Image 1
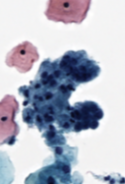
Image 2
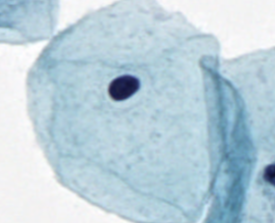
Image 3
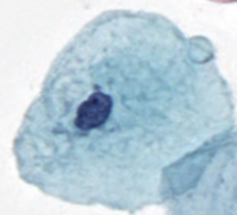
Cervical Pap test under the microscope.
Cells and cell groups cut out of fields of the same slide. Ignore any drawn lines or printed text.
Image 1: endocervical glandular cell(s)
Image 2: superficial squamous cell(s)
Image 3: intermediate squamous cell(s)